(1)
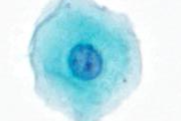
Cervical cytology, Papanicolaou stain.
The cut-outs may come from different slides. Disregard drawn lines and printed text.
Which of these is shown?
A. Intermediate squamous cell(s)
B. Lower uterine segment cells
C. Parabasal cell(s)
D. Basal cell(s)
A. Intermediate squamous cell(s)
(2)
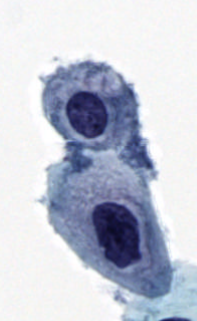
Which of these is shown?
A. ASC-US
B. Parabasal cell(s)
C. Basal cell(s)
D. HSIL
D. HSIL
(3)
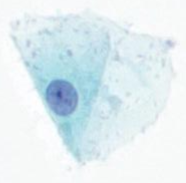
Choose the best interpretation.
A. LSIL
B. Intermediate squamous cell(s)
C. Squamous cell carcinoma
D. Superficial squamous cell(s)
B. Intermediate squamous cell(s)